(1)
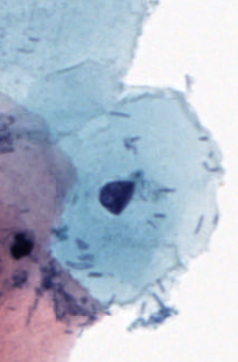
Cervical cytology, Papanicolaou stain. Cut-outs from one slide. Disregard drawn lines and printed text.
{"finding": "intermediate squamous cell(s)", "category": "normal cellular component"}
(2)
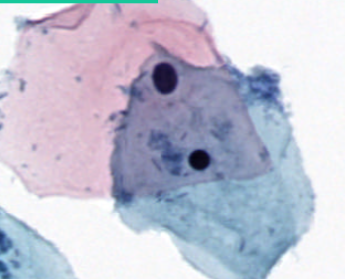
{"finding": "superficial squamous cell(s)", "category": "normal cellular component"}
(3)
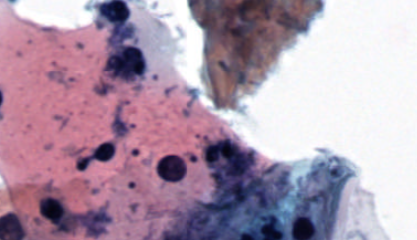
{"finding": "superficial squamous cell(s)", "category": "normal cellular component"}